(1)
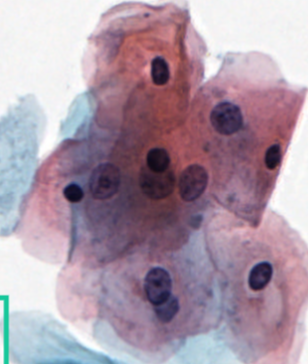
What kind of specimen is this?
Pap test, light microscopy.
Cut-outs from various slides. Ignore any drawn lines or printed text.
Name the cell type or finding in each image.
Interpretation: squamous cell(s) with repair.
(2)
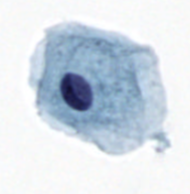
Intermediate squamous cell(s). Category: normal cellular component.
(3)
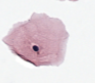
This shows superficial squamous cell(s).
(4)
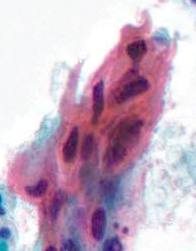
Squamous cell carcinoma.
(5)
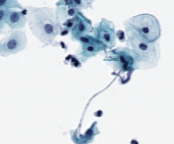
Fungal organisms morphologically consistent with Candida spp. Category: organism.
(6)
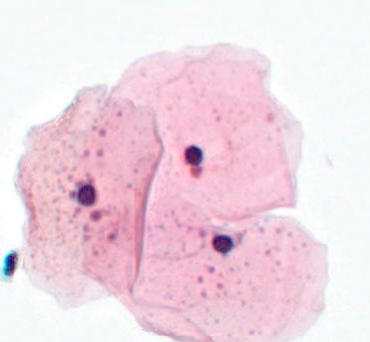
The finding here is superficial squamous cell(s).
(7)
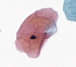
Interpretation: superficial squamous cell(s).
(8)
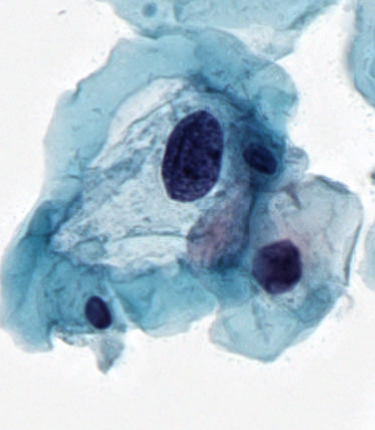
LSIL. Category: epithelial cell abnormality, squamous.